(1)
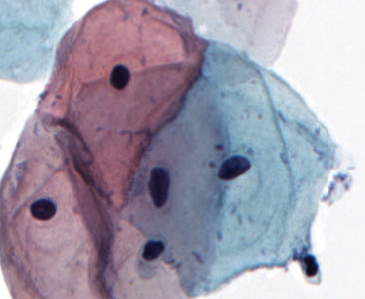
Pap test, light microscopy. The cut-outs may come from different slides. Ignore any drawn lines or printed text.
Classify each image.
Interpretation: superficial squamous cell(s).
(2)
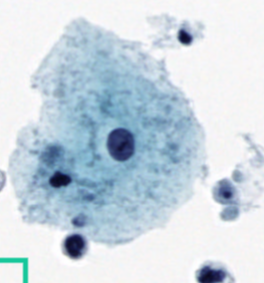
The finding here is intermediate squamous cell(s).
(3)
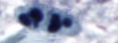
Read as neutrophil(s).
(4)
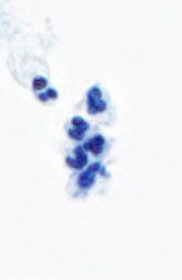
Interpretation: neutrophil(s).
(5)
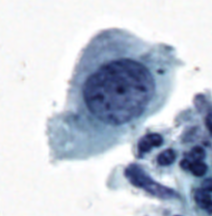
This shows atypical squamous cells, cannot exclude HSIL (ASC-H).